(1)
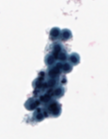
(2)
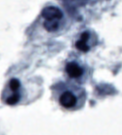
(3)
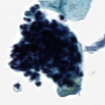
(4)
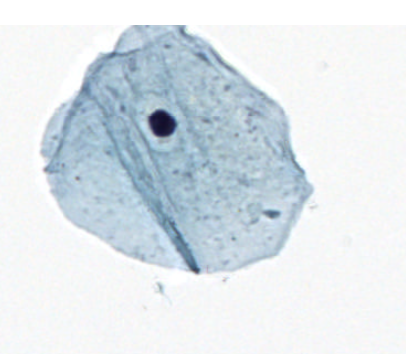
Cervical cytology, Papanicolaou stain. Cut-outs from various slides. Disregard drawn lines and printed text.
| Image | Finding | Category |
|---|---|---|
| 1 | parabasal cell(s) | normal cellular component |
| 2 | polymorphonuclear neutrophil(s) | - |
| 3 | polymorphonuclear neutrophil(s) | - |
| 4 | superficial squamous cell(s) | normal cellular component |